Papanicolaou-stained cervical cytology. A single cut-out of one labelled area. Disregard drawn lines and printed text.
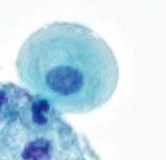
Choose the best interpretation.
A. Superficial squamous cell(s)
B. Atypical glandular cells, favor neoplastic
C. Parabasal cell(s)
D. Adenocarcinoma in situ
C. Parabasal cell(s)